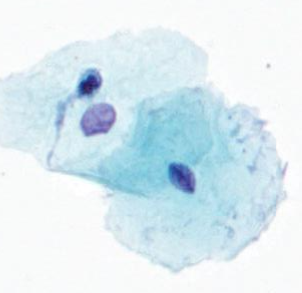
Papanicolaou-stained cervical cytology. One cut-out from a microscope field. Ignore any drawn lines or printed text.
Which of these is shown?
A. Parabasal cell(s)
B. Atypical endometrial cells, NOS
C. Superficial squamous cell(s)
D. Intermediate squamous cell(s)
D. Intermediate squamous cell(s)